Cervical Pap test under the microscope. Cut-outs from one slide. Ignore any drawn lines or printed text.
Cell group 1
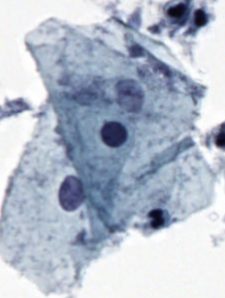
Finding: intermediate squamous cell(s)
Category: normal cellular component
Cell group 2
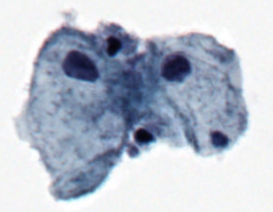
Finding: intermediate squamous cell(s)
Category: normal cellular component
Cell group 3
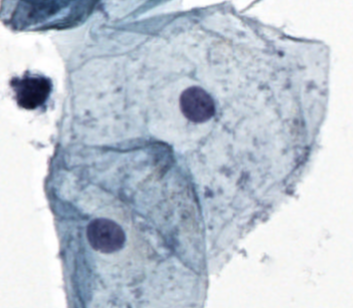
Finding: intermediate squamous cell(s)
Category: normal cellular component